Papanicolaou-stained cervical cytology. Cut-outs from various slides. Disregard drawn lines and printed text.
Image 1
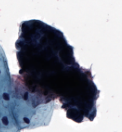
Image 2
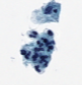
{"image_1": "atypical glandular cells, NOS", "image_2": "neutrophil(s)"}